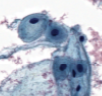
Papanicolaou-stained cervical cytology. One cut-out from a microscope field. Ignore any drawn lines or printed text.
The finding here is squamous metaplasia.